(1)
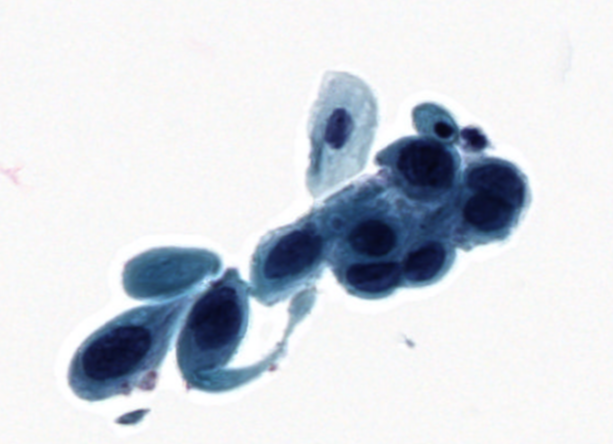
Cervical Pap test under the microscope.
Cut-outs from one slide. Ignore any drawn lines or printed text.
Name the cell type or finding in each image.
HSIL. Category: epithelial cell abnormality, squamous.
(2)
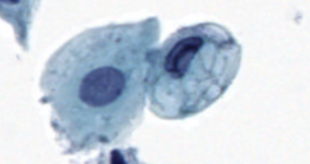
Parabasal cell(s).
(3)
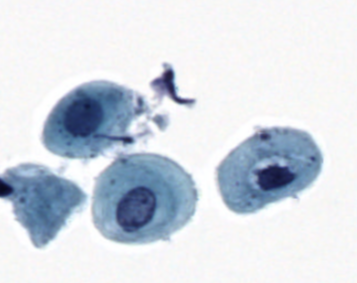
Seen here: parabasal cell(s) (category: normal cellular component).
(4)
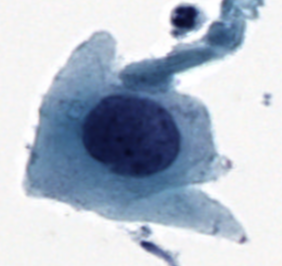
ASC-H. Category: epithelial cell abnormality, squamous.
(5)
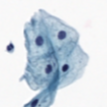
The finding here is intermediate squamous cell(s).